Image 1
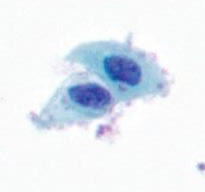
Cervical Pap test under the microscope.
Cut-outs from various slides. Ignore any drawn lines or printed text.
The finding here is ASC-H.
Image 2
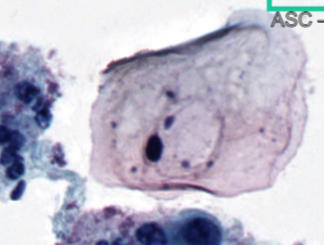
Superficial squamous cell(s). Category: normal cellular component.
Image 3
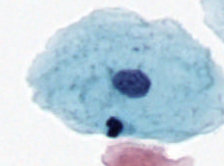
This shows intermediate squamous cell(s).
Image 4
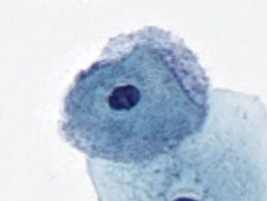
Seen here: Gardnerella vaginalis (category: organism).
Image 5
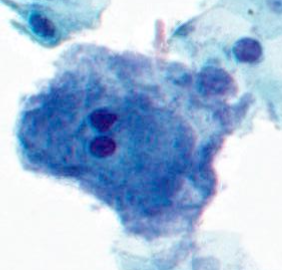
Gardnerella vaginalis. Category: organism.
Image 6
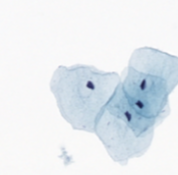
The finding here is superficial squamous cell(s).
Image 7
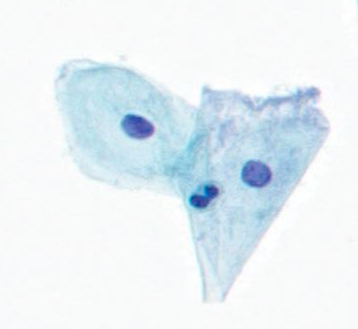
Seen here: intermediate squamous cell(s) (category: normal cellular component).
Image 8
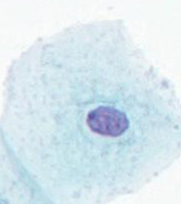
Intermediate squamous cell(s).